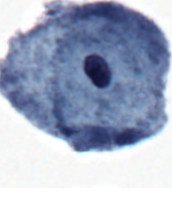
Papanicolaou-stained cervical cytology.
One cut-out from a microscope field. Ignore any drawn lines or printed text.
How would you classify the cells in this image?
Interpretation: Gardnerella vaginalis (shift in flora suggestive of bacterial vaginosis).